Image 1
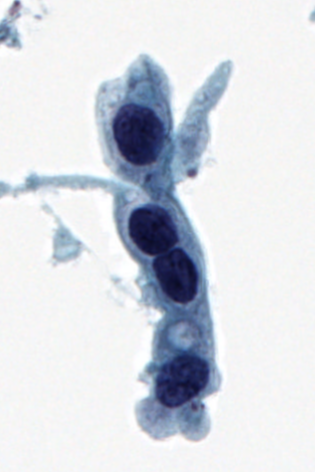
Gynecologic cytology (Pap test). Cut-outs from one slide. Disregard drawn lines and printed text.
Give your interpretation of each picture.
ASC-H. Category: epithelial cell abnormality, squamous.
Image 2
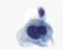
Read as ASC-H.
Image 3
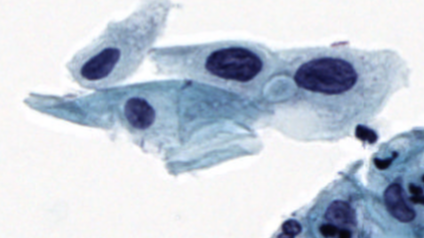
This shows ASC-H.
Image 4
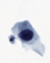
This shows ASC-H.
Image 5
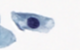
Interpretation: LSIL.
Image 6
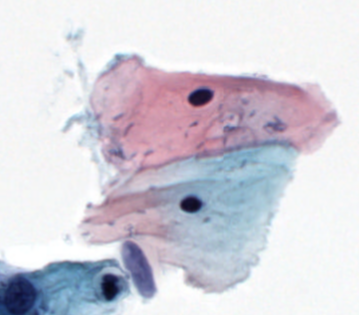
Interpretation: superficial squamous cell(s).